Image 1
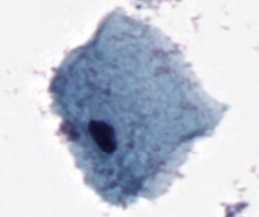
Papanicolaou-stained cervical cytology.
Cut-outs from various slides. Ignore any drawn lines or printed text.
The finding here is superficial squamous cell(s).
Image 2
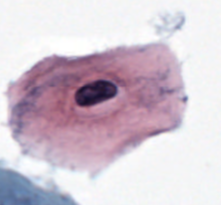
The finding here is superficial squamous cell(s).
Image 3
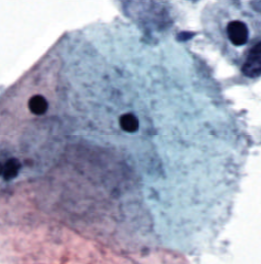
Seen here: Gardnerella vaginalis (category: organism).
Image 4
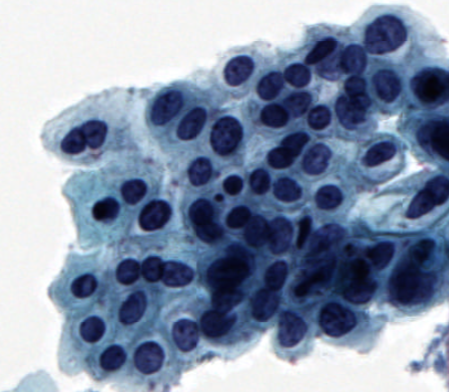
Read as high-grade squamous intraepithelial lesion (HSIL).
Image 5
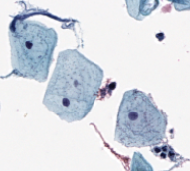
This shows intermediate squamous cell(s).